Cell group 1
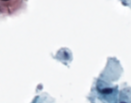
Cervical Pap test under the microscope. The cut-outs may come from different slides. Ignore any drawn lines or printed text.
The finding here is Trichomonas vaginalis.
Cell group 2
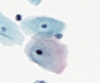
Read as superficial squamous cell(s).